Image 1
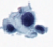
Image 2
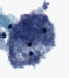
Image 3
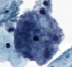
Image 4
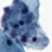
Papanicolaou-stained cervical cytology.
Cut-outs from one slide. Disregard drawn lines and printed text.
Image 1: ASC-H
Image 2: shift in flora suggestive of bacterial vaginosis
Image 3: shift in flora suggestive of bacterial vaginosis
Image 4: shift in flora suggestive of bacterial vaginosis